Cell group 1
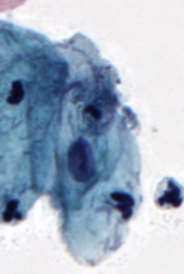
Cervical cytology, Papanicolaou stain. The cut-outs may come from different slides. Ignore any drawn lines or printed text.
{"finding": "intermediate squamous cell(s)", "category": "normal cellular component"}
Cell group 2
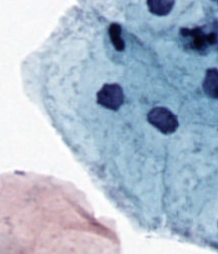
{"finding": "superficial squamous cell(s)", "category": "normal cellular component"}
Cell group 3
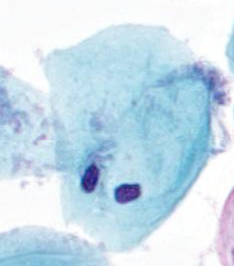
{"finding": "superficial squamous cell(s)", "category": "normal cellular component"}
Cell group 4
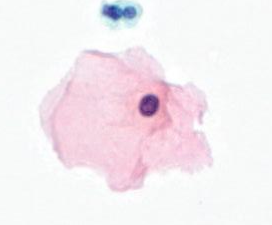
{"finding": "superficial squamous cell(s)", "category": "normal cellular component"}